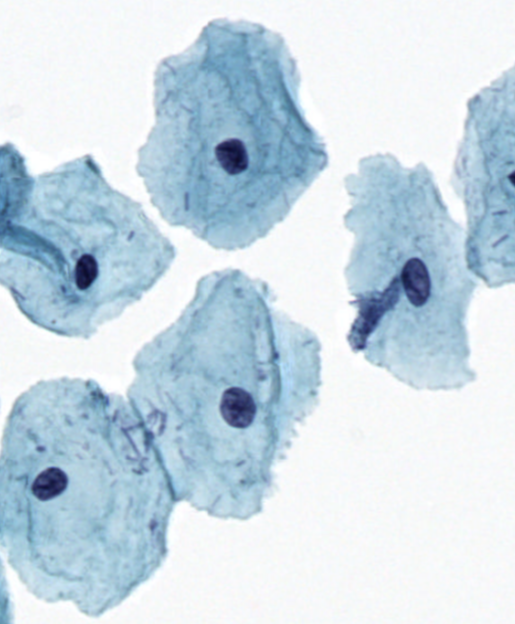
Papanicolaou-stained cervical cytology.
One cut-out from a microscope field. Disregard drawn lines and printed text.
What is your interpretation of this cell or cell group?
Interpretation: intermediate squamous cell(s).